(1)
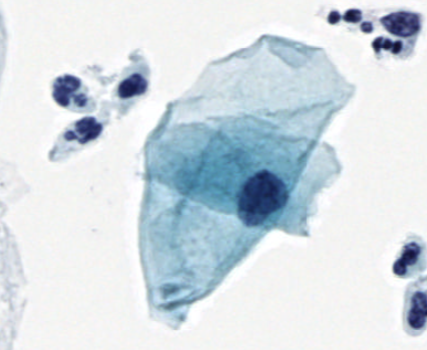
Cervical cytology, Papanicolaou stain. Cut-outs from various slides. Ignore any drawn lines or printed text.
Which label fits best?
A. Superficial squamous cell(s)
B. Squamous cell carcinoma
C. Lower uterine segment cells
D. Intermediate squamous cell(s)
D. Intermediate squamous cell(s)
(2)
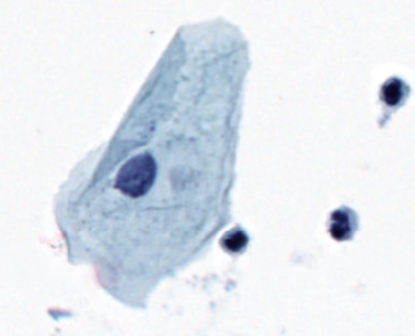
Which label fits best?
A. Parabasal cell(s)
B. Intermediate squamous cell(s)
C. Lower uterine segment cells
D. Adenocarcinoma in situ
B. Intermediate squamous cell(s)
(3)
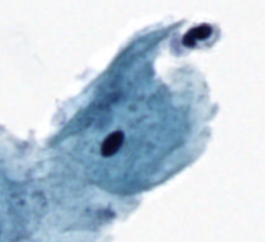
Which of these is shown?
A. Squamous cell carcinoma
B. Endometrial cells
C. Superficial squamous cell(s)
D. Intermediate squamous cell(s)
C. Superficial squamous cell(s)